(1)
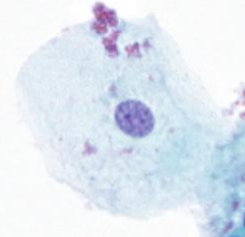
Cervical Pap test under the microscope.
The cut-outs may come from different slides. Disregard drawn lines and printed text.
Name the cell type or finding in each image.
Interpretation: intermediate squamous cell(s).
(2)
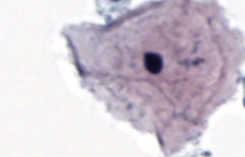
Seen here: superficial squamous cell(s) (category: normal cellular component).
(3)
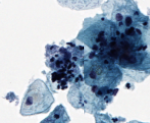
The finding here is neutrophil(s).
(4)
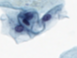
Seen here: atypical squamous cells of undetermined significance (ASC-US) (category: epithelial cell abnormality, squamous).
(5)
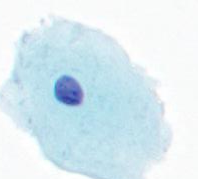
Interpretation: intermediate squamous cell(s).
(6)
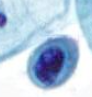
ASC-H. Category: epithelial cell abnormality, squamous.